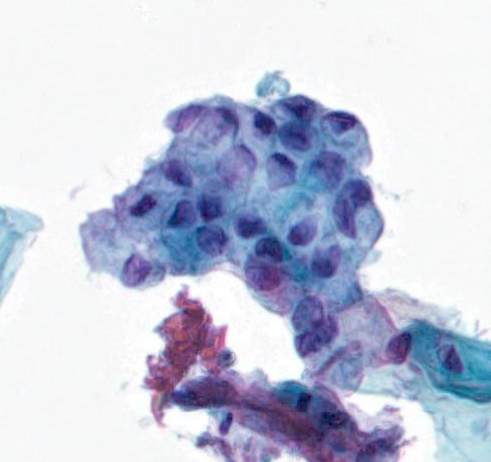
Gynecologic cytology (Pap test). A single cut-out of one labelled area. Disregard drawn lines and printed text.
This shows endocervical glandular cell(s).